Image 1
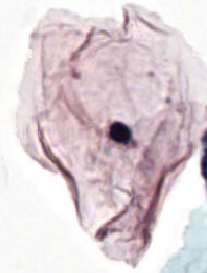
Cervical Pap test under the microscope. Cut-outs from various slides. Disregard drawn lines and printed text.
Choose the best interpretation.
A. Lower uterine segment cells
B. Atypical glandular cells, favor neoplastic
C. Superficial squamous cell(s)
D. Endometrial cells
C. Superficial squamous cell(s)
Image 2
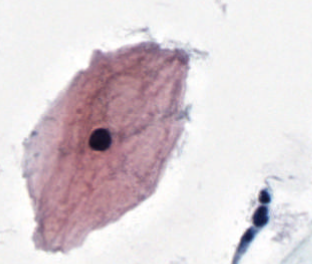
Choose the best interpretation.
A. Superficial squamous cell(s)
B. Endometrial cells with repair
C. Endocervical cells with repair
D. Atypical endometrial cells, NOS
A. Superficial squamous cell(s)
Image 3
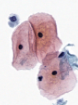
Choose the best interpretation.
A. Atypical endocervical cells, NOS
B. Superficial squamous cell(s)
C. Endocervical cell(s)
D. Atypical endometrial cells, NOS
B. Superficial squamous cell(s)